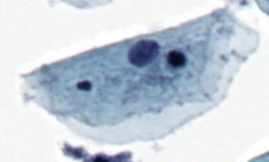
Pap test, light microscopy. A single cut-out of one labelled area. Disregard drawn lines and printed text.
Read as intermediate squamous cell(s).